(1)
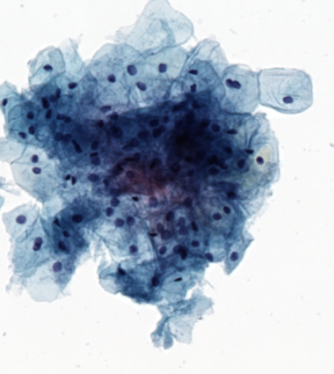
Pap test, light microscopy.
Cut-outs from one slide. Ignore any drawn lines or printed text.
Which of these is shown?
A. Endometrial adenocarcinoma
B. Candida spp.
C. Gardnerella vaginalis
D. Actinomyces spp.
C. Gardnerella vaginalis
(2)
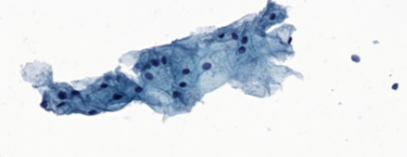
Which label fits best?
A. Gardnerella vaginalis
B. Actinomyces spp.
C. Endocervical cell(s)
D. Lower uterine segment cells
A. Gardnerella vaginalis